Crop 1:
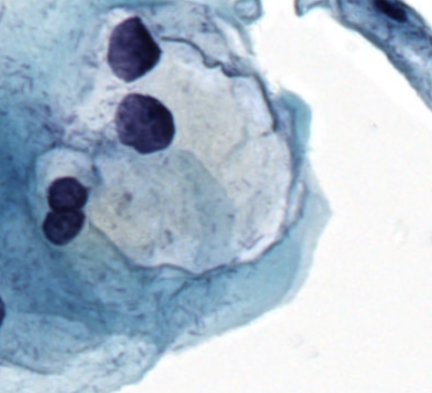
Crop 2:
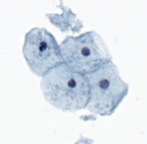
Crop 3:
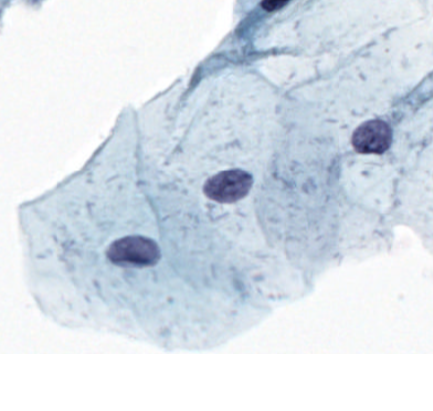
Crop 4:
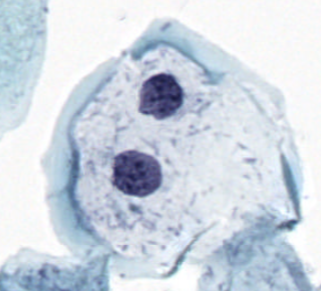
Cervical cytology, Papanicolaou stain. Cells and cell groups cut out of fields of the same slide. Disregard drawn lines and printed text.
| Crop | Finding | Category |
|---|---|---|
| 1 | low-grade squamous intraepithelial lesion (LSIL) | epithelial cell abnormality, squamous |
| 2 | intermediate squamous cell(s) | normal cellular component |
| 3 | intermediate squamous cell(s) | normal cellular component |
| 4 | ASC-US | epithelial cell abnormality, squamous |